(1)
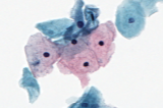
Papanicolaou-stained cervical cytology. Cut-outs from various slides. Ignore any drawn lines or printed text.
{"finding": "superficial squamous cell(s)", "category": "normal cellular component"}
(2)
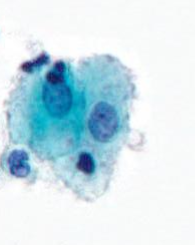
{"finding": "squamous metaplasia", "category": "non-neoplastic finding"}
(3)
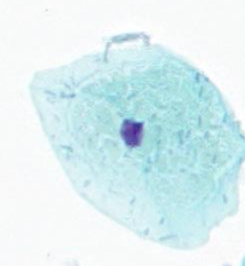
{"finding": "superficial squamous cell(s)", "category": "normal cellular component"}